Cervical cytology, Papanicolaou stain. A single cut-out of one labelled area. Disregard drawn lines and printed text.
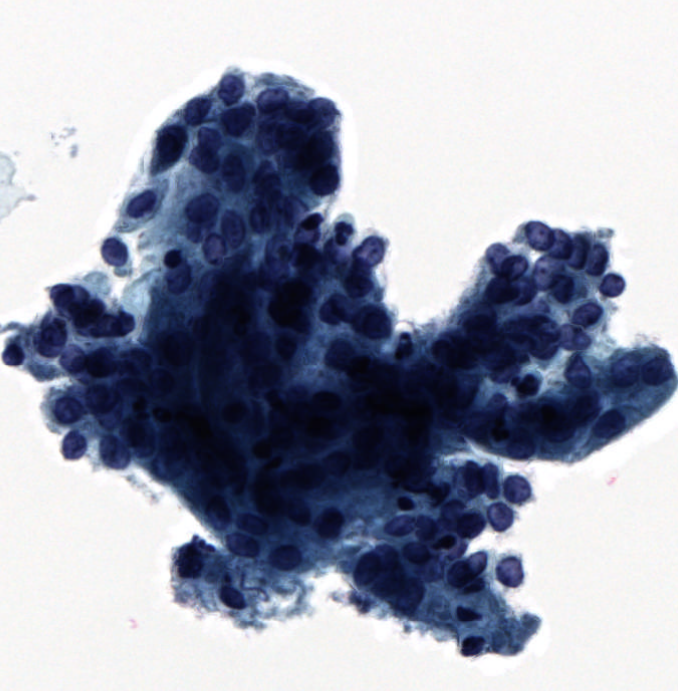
Finding: HSIL
Category: epithelial cell abnormality, squamous